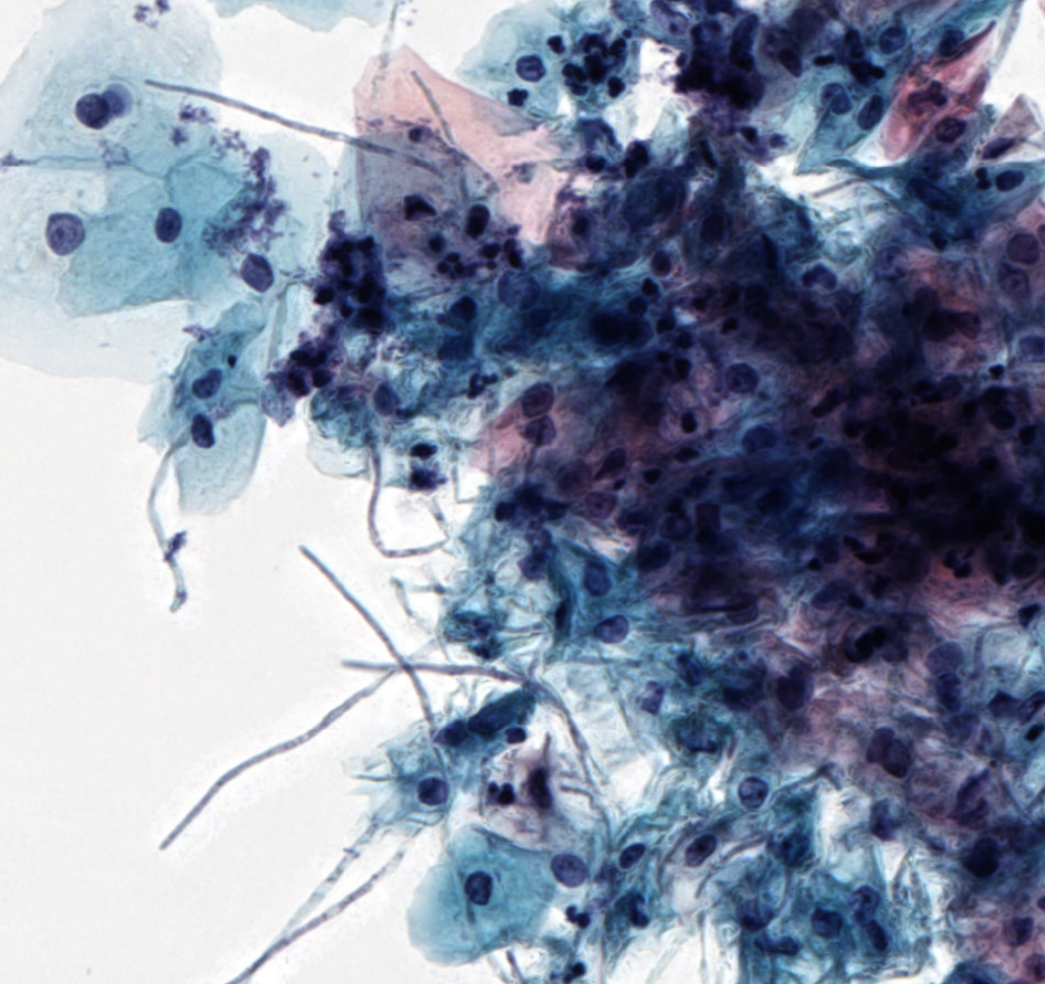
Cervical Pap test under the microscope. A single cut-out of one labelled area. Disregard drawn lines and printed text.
Read as Candida spp.